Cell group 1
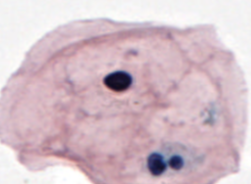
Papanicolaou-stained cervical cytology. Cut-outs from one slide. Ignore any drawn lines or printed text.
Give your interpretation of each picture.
Seen here: superficial squamous cell(s) (category: normal cellular component).
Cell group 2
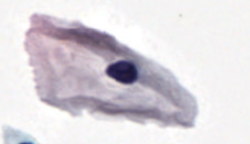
Superficial squamous cell(s).
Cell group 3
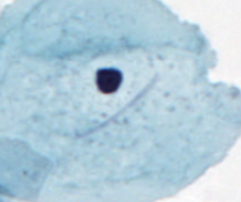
This shows superficial squamous cell(s).
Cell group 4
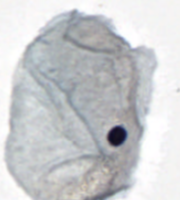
Superficial squamous cell(s). Category: normal cellular component.
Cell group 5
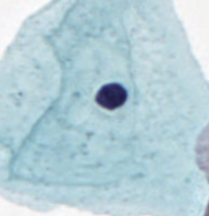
Superficial squamous cell(s).